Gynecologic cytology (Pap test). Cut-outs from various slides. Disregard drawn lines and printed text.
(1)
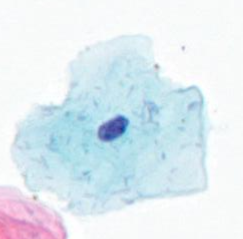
Intermediate squamous cell(s).
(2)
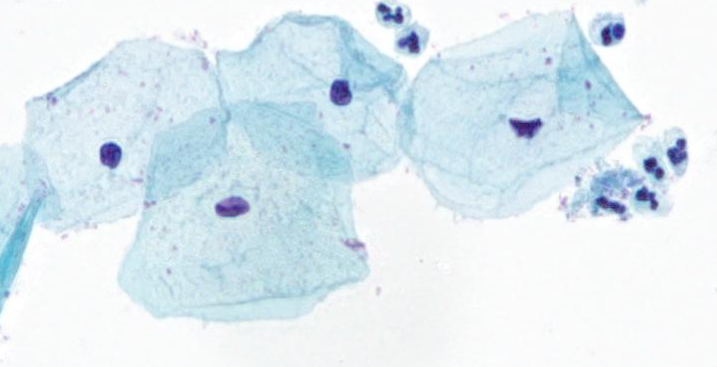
Read as intermediate squamous cell(s).
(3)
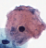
Read as superficial squamous cell(s).